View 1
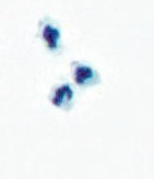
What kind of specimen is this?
Pap test, light microscopy.
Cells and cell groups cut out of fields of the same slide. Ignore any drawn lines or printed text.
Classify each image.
The finding here is neutrophil(s).
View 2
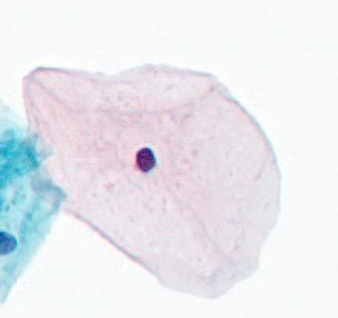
Seen here: superficial squamous cell(s) (category: normal cellular component).